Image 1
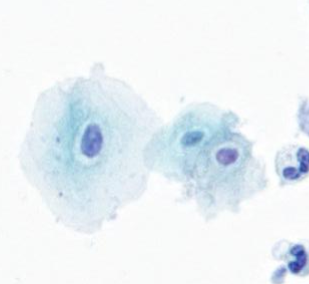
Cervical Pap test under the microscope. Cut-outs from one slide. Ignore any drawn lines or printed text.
Finding: squamous cell(s) with a perinuclear halo
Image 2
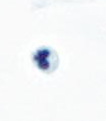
Finding: polymorphonuclear neutrophil(s)